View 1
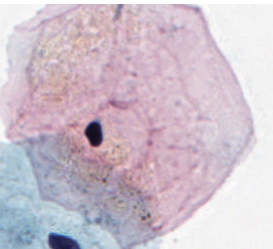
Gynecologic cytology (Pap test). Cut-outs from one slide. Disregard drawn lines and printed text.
Superficial squamous cell(s).
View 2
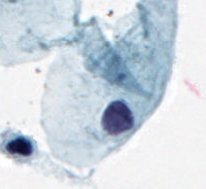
The finding here is intermediate squamous cell(s).
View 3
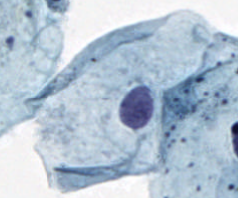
This shows intermediate squamous cell(s).
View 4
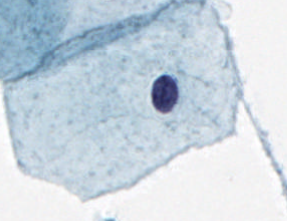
Interpretation: superficial squamous cell(s).
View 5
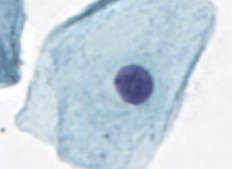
This shows intermediate squamous cell(s).
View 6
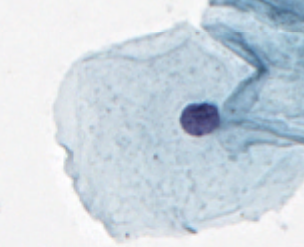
Intermediate squamous cell(s). Category: normal cellular component.
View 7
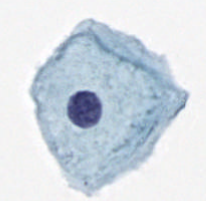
Intermediate squamous cell(s). Category: normal cellular component.
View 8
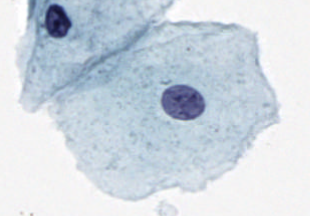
The finding here is intermediate squamous cell(s).